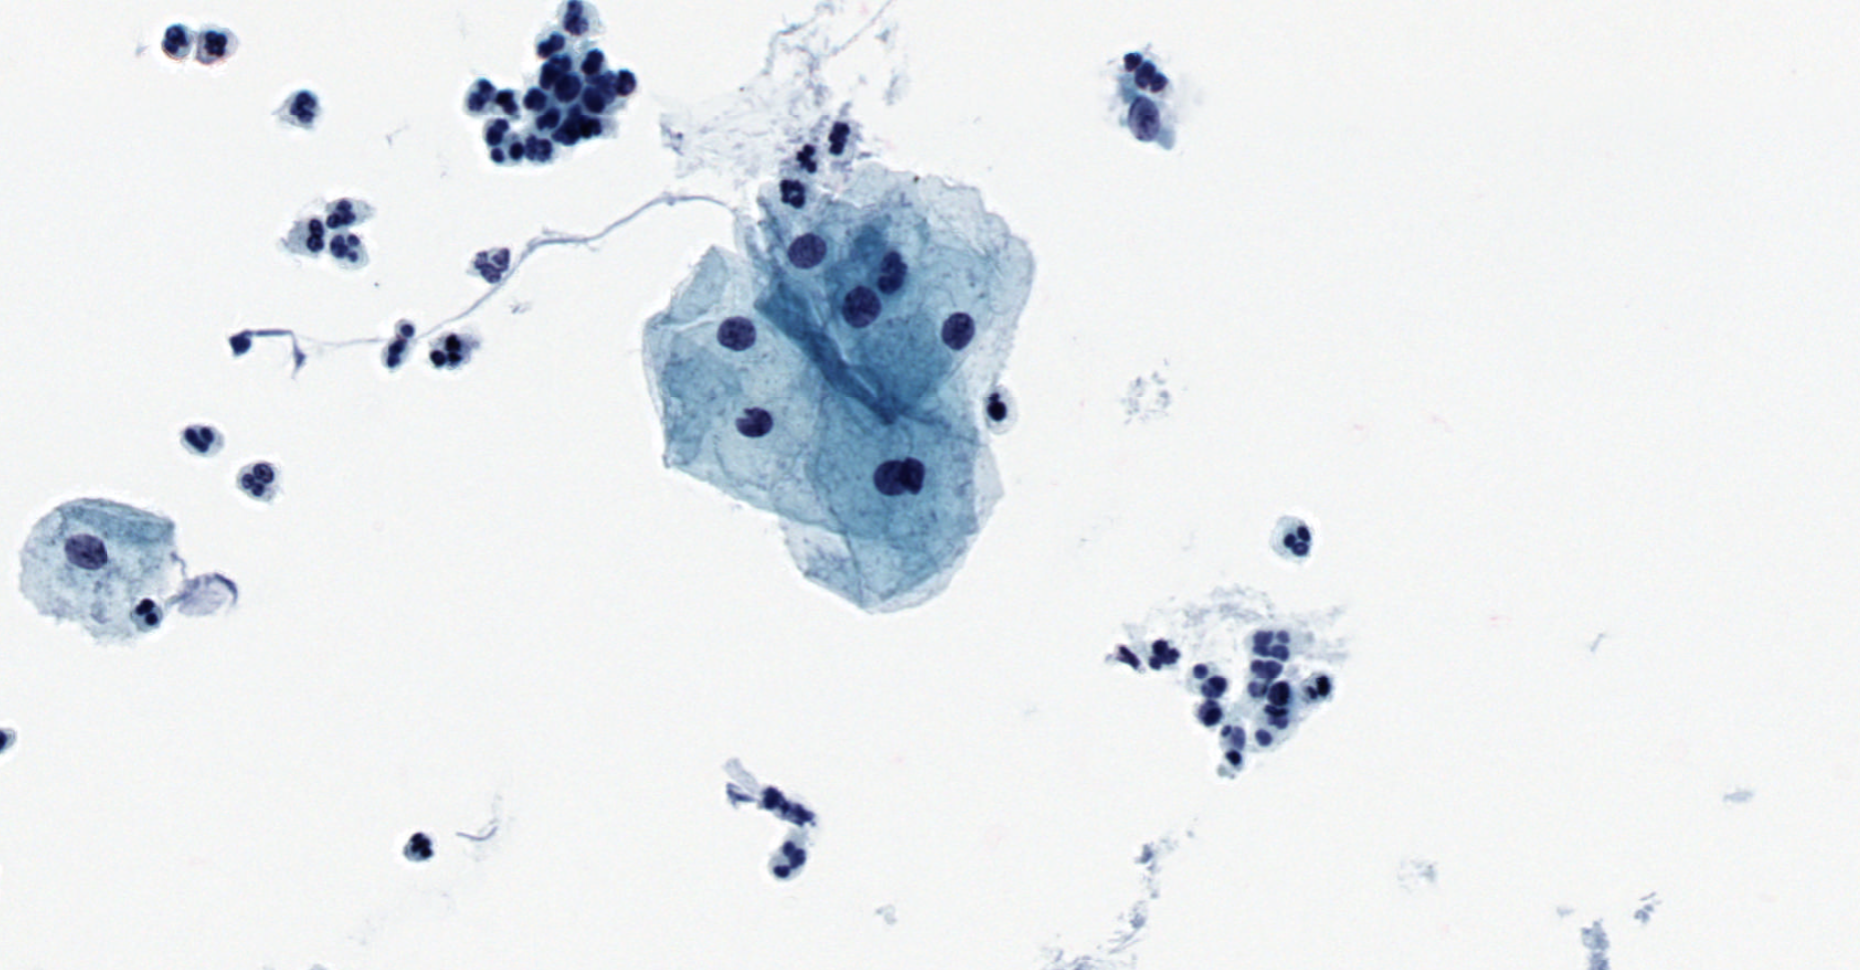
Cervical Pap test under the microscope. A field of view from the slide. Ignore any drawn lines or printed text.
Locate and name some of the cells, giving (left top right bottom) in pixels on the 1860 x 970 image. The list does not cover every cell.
1. Intermediate squamous cell(s): (0 423 262 711)
2. Intermediate squamous cell(s): (621 160 1149 641)